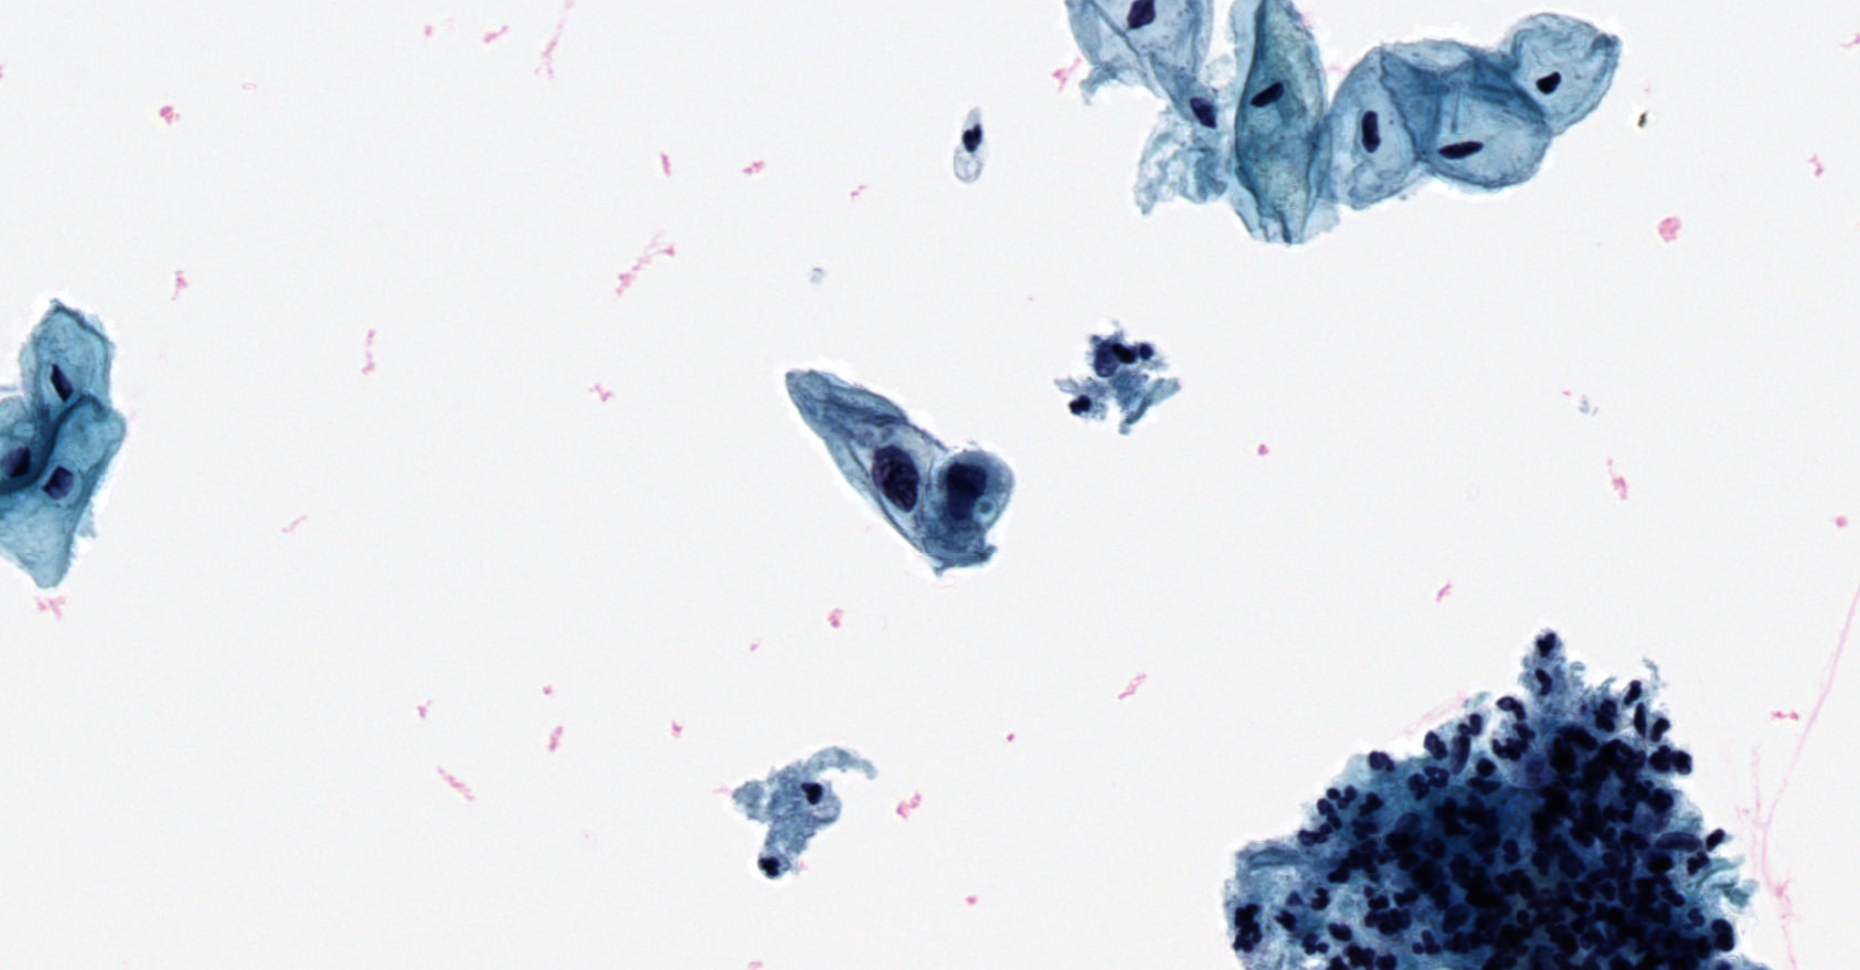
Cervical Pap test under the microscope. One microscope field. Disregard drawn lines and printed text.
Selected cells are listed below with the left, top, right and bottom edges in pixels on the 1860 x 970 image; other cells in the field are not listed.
- left=0, top=281, right=223, bottom=628: superficial squamous cell(s)
- left=701, top=335, right=1071, bottom=598: high-grade squamous intraepithelial lesion (HSIL)
- left=1407, top=0, right=1639, bottom=230: superficial squamous cell(s)